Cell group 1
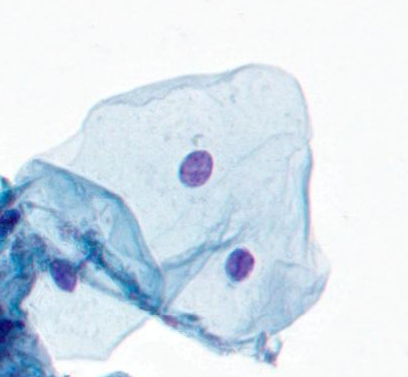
Papanicolaou-stained cervical cytology.
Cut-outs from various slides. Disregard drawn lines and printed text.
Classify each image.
The finding here is intermediate squamous cell(s).
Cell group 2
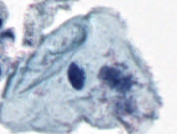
The finding here is intermediate squamous cell(s).
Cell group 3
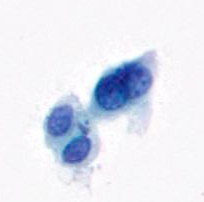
The finding here is HSIL.
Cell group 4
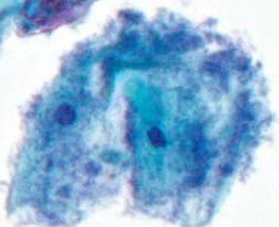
Interpretation: Gardnerella vaginalis (shift in flora suggestive of bacterial vaginosis).